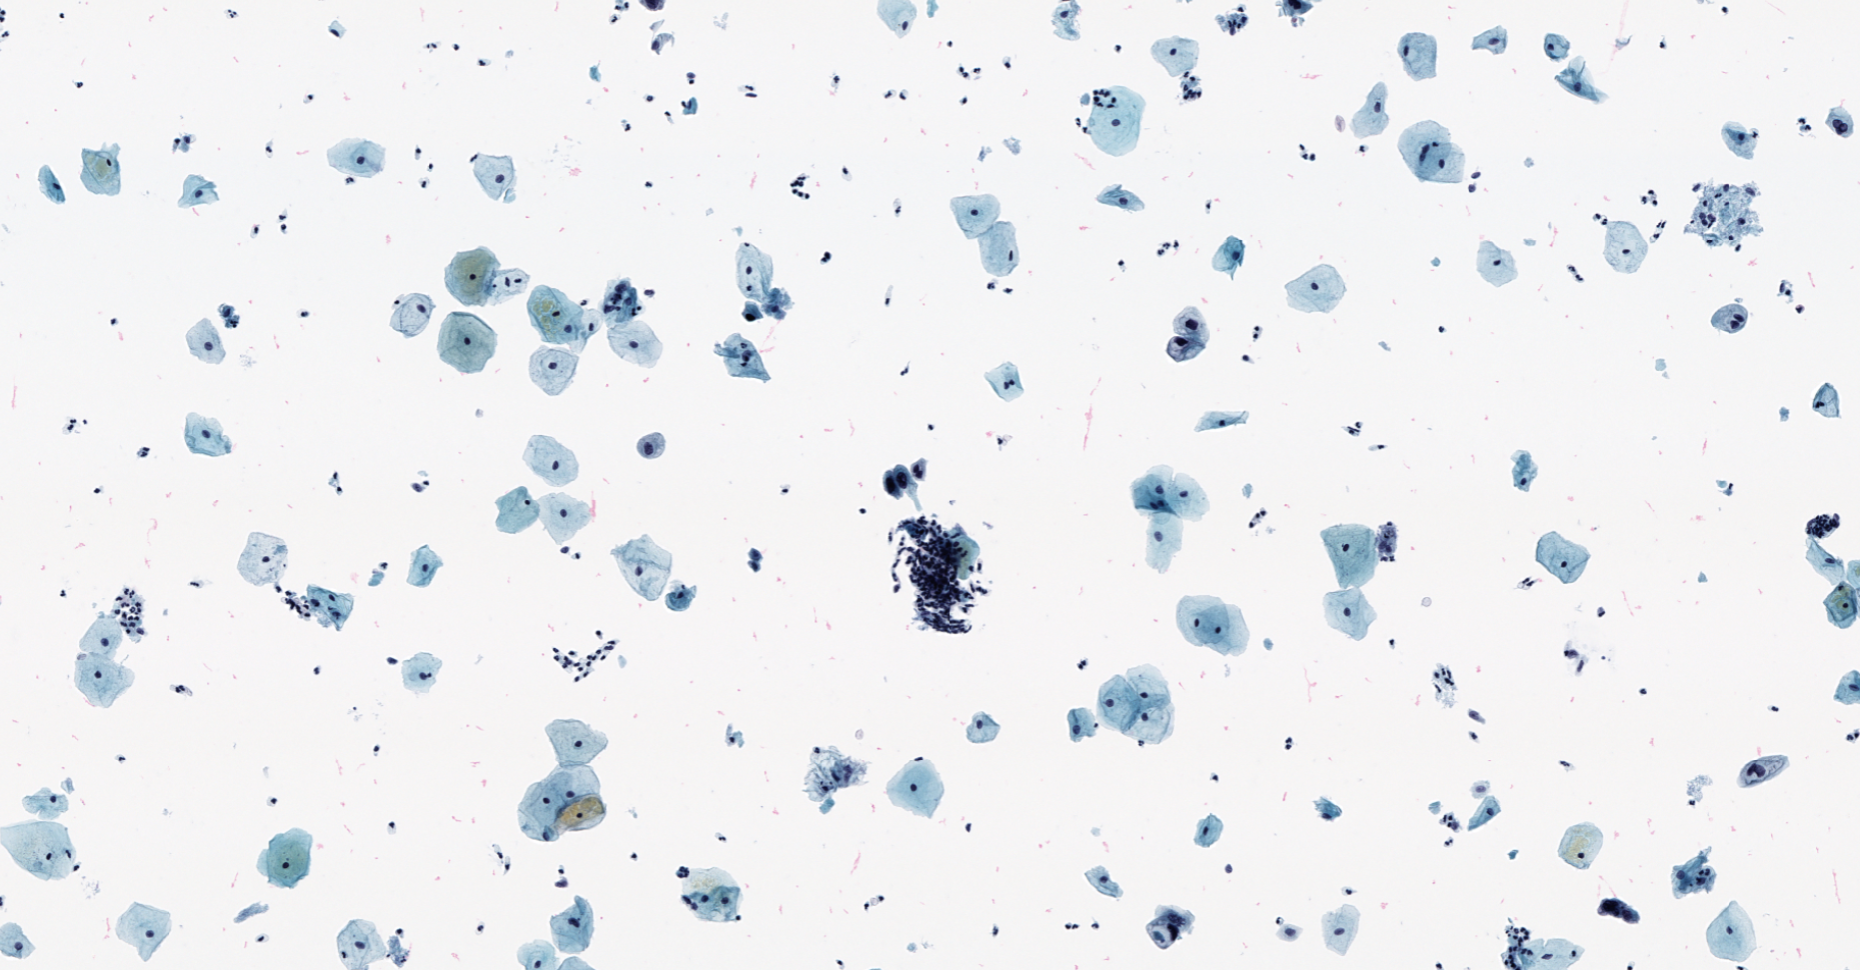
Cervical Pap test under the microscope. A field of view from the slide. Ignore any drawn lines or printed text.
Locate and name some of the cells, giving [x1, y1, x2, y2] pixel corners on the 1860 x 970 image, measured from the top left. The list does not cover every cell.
- [837, 423, 1047, 534]: HSIL